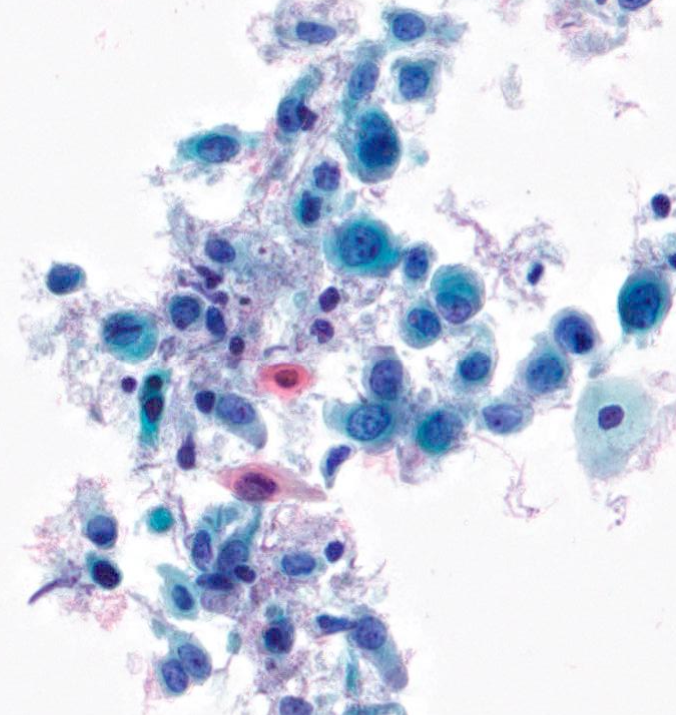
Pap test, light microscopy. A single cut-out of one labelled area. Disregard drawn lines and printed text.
Finding: squamous cell carcinoma
Category: epithelial cell abnormality, squamous